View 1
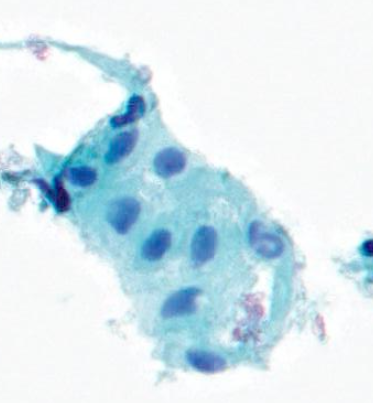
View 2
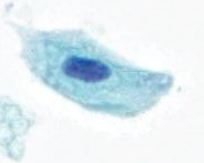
Cervical cytology, Papanicolaou stain.
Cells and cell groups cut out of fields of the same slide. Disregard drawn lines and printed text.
View 1: squamous metaplasia
View 2: squamous metaplasia